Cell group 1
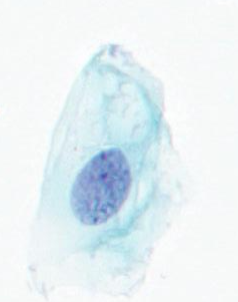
Cervical Pap test under the microscope.
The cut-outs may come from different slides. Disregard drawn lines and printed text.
{"finding": "LSIL", "category": "epithelial cell abnormality, squamous"}
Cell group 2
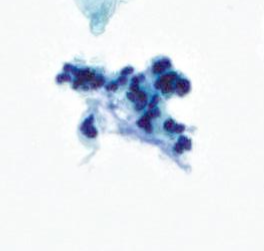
{"finding": "neutrophil(s)"}
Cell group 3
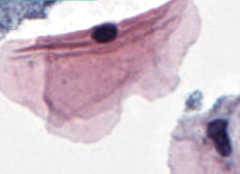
{"finding": "superficial squamous cell(s)", "category": "normal cellular component"}
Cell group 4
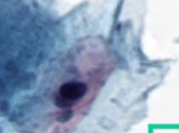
{"finding": "intermediate squamous cell(s)", "category": "normal cellular component"}